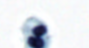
Pap test, light microscopy.
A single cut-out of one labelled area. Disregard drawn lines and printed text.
Polymorphonuclear neutrophil(s).